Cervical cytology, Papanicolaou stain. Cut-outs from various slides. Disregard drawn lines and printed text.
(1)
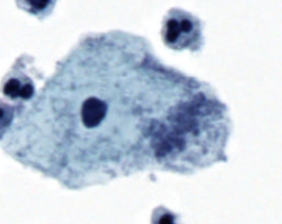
Seen here: intermediate squamous cell(s) (category: normal cellular component).
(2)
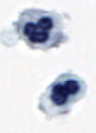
The finding here is polymorphonuclear neutrophil(s).
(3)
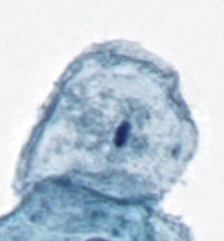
Superficial squamous cell(s).